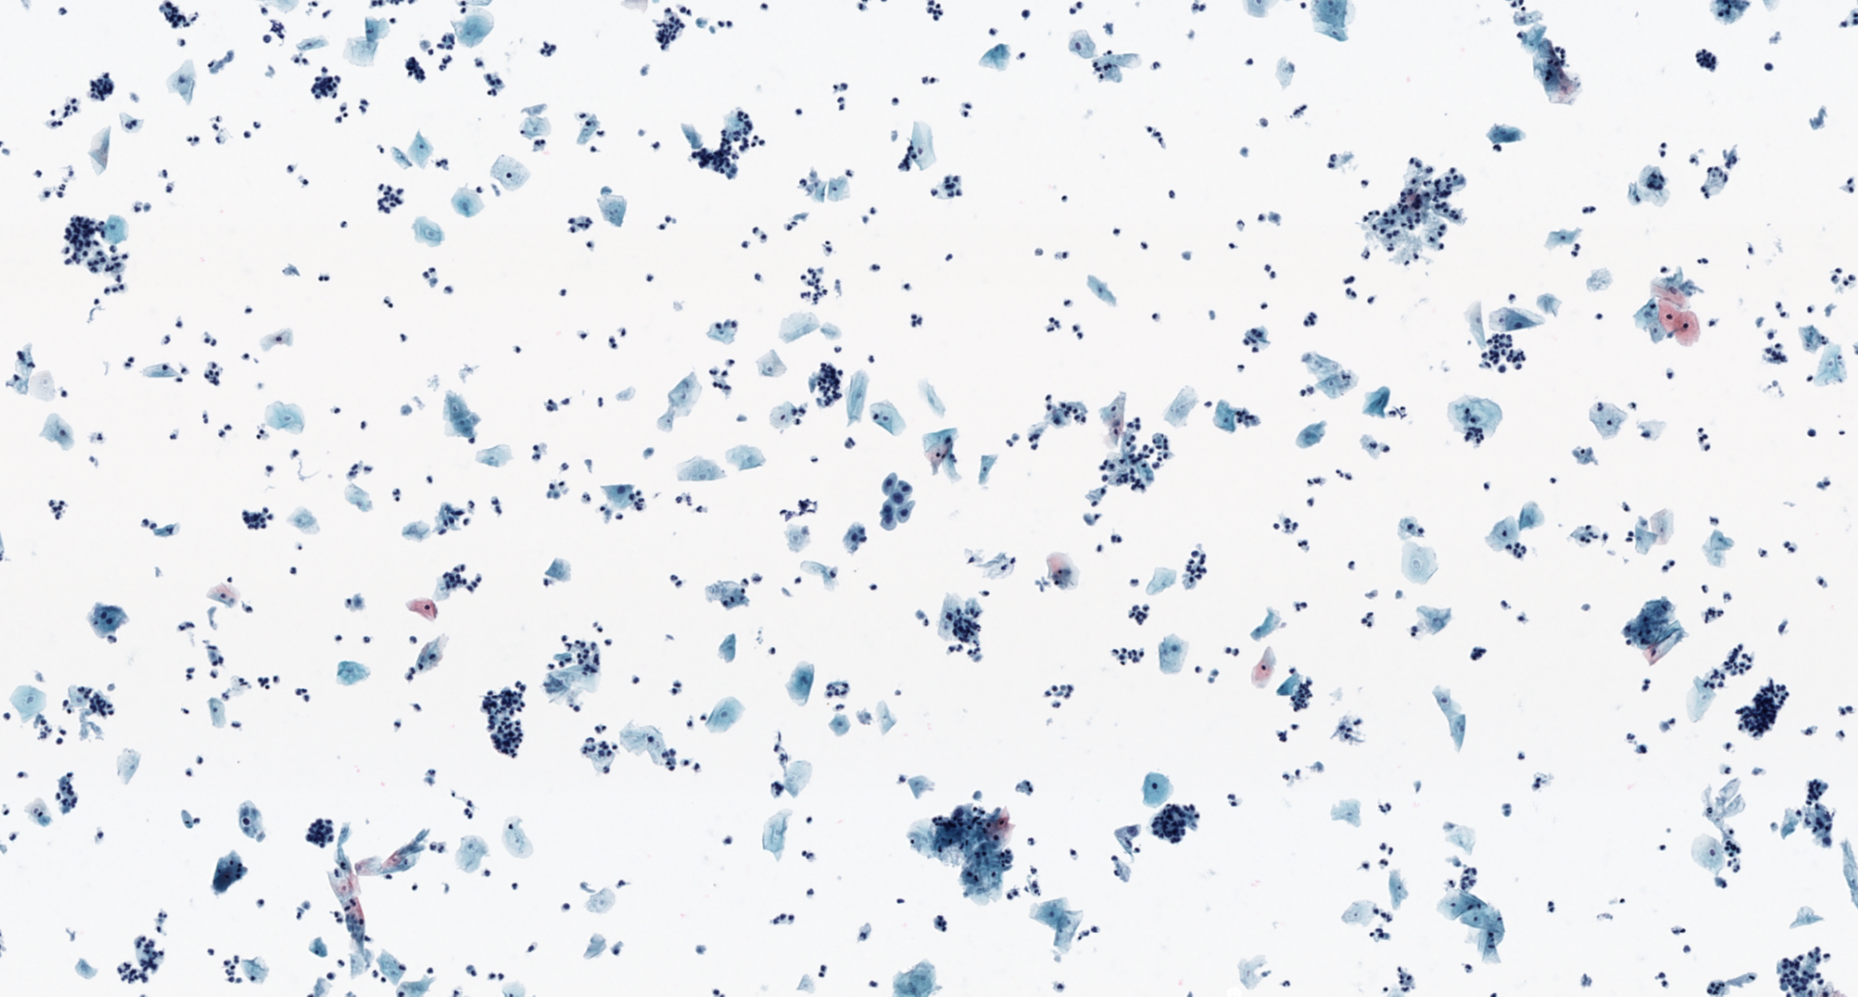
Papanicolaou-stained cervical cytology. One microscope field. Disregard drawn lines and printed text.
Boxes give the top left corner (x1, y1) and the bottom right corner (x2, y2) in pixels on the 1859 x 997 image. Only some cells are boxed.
1. Squamous cell(s) with a perinuclear halo: x1=233, y1=792, x2=268, y2=842